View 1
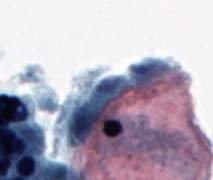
Papanicolaou-stained cervical cytology.
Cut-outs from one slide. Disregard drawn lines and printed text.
Finding: Trichomonas vaginalis
Category: organism
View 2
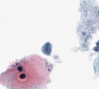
Finding: Trichomonas vaginalis
Category: organism
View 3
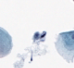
Finding: Trichomonas vaginalis
Category: organism
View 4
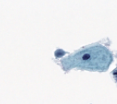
Finding: Trichomonas vaginalis
Category: organism